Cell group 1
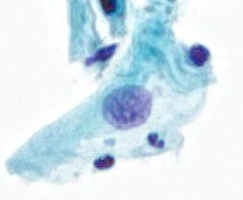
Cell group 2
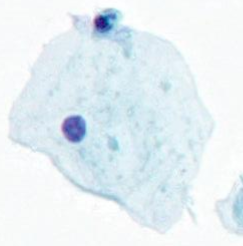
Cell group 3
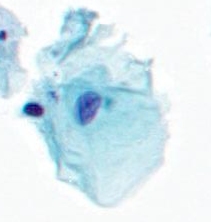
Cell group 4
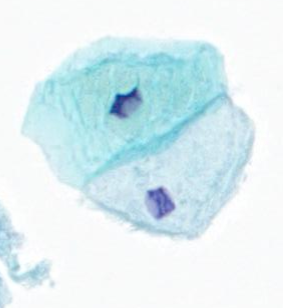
Cervical Pap test under the microscope.
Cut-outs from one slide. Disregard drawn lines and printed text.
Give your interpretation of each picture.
Cell group 1: ASC-US
Cell group 2: intermediate squamous cell(s)
Cell group 3: intermediate squamous cell(s)
Cell group 4: intermediate squamous cell(s)